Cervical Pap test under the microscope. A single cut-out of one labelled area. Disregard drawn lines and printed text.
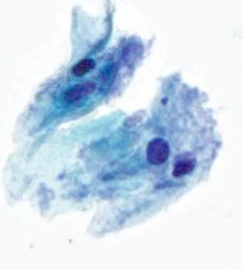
Gardnerella vaginalis (shift in flora suggestive of bacterial vaginosis). Category: organism.